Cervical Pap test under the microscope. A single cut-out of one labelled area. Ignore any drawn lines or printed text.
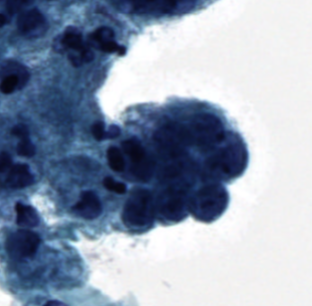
Finding: endocervical glandular cell(s)
Category: normal cellular component